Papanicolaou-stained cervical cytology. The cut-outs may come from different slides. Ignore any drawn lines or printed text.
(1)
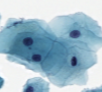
Interpretation: intermediate squamous cell(s).
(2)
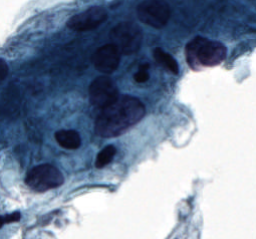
The finding here is LSIL.
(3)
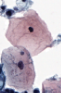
Read as superficial squamous cell(s).